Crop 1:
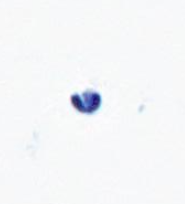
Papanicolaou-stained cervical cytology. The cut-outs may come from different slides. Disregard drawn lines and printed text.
Read as polymorphonuclear neutrophil(s).
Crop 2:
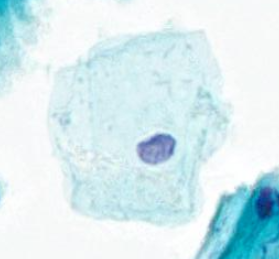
Seen here: superficial squamous cell(s) (category: normal cellular component).
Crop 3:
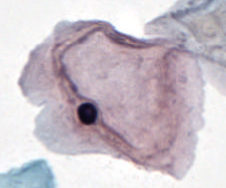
Interpretation: superficial squamous cell(s).